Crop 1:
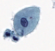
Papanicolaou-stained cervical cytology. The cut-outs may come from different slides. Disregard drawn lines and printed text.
Finding: squamous metaplasia
Category: non-neoplastic finding
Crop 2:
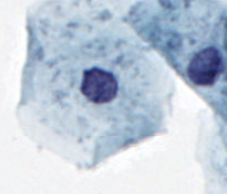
Finding: intermediate squamous cell(s)
Category: normal cellular component
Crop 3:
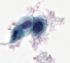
Finding: atypical squamous cells, cannot exclude HSIL (ASC-H)
Category: epithelial cell abnormality, squamous
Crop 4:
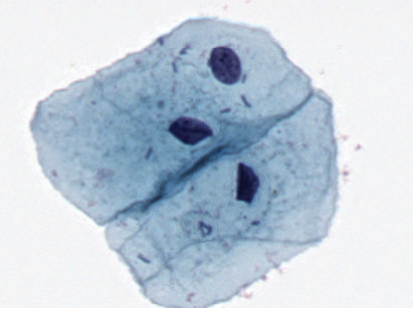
Finding: intermediate squamous cell(s)
Category: normal cellular component